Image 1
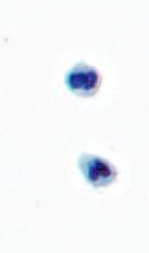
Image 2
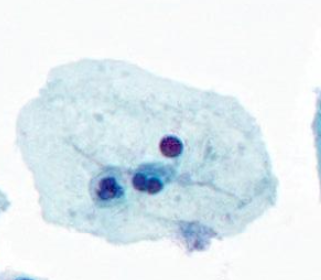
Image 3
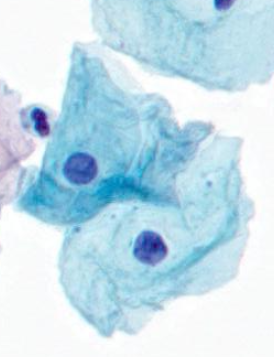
Cervical Pap test under the microscope.
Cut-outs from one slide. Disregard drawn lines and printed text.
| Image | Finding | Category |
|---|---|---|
| 1 | neutrophil(s) | - |
| 2 | superficial squamous cell(s) | normal cellular component |
| 3 | intermediate squamous cell(s) | normal cellular component |